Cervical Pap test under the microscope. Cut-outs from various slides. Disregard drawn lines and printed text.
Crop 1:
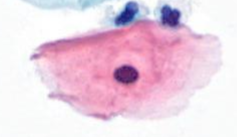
{"finding": "superficial squamous cell(s)", "category": "normal cellular component"}
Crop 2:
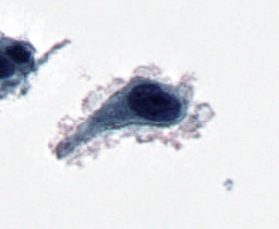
{"finding": "atypical glandular cells, NOS", "category": "epithelial cell abnormality, glandular"}